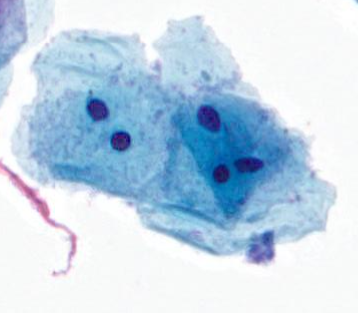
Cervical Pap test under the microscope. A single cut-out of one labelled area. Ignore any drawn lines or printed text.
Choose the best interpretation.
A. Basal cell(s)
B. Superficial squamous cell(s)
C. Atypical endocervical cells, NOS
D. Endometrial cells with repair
B. Superficial squamous cell(s)